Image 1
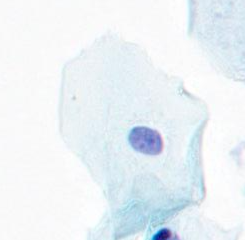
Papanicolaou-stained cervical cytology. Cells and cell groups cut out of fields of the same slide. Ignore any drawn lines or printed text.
Finding: intermediate squamous cell(s)
Category: normal cellular component
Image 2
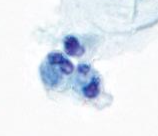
Finding: neutrophil(s)